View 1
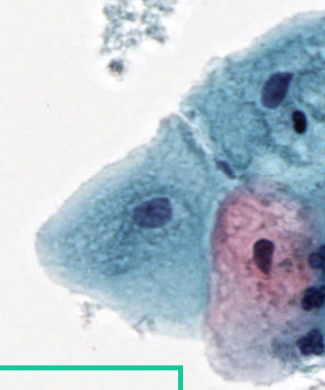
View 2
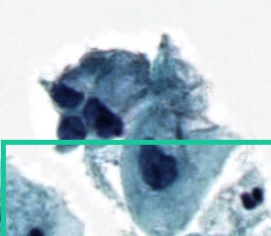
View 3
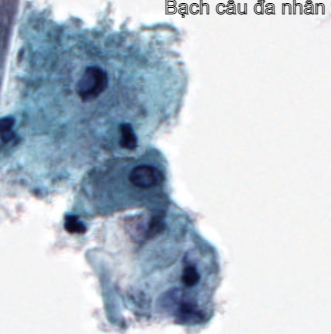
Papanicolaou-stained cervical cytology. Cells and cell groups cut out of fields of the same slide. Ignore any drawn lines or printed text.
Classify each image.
View 1: intermediate squamous cell(s)
View 2: endocervical glandular cell(s)
View 3: Gardnerella vaginalis